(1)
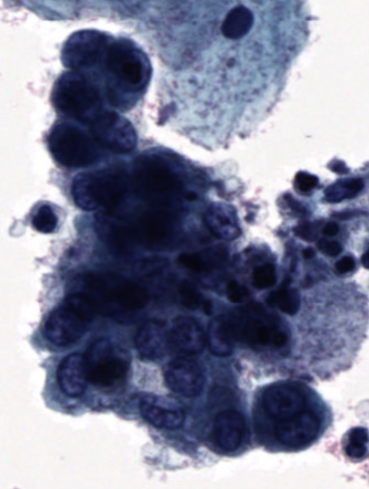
Pap test, light microscopy.
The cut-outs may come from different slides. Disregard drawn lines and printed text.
Seen here: cellular changes consistent with herpes simplex virus (category: organism).
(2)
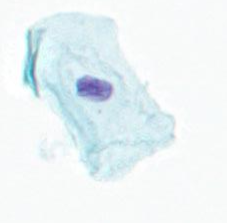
Interpretation: intermediate squamous cell(s).
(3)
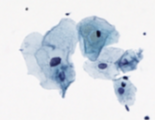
The finding here is intermediate squamous cell(s).
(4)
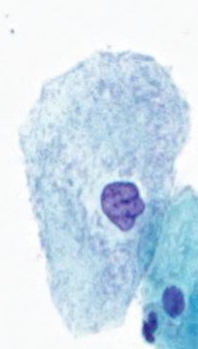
Interpretation: shift in flora suggestive of bacterial vaginosis.